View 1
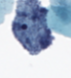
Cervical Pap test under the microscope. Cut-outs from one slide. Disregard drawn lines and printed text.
Shift in flora suggestive of bacterial vaginosis. Category: organism.
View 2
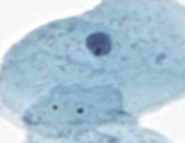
Interpretation: superficial squamous cell(s).
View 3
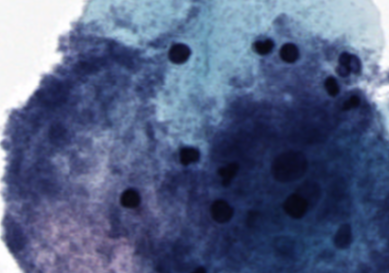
Read as shift in flora suggestive of bacterial vaginosis.
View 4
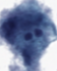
Interpretation: shift in flora suggestive of bacterial vaginosis.
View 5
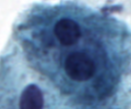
The finding here is shift in flora suggestive of bacterial vaginosis.
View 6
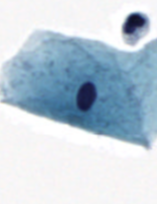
Seen here: superficial squamous cell(s) (category: normal cellular component).